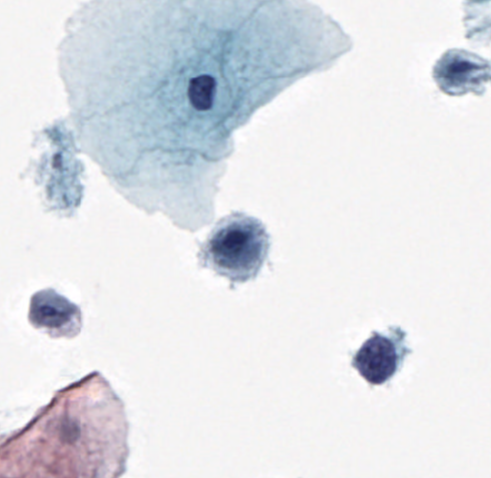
Papanicolaou-stained cervical cytology.
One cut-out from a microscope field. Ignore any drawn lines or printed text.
This shows Trichomonas vaginalis.